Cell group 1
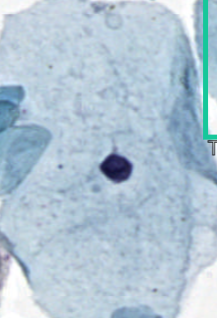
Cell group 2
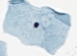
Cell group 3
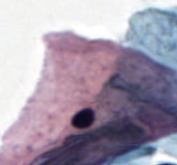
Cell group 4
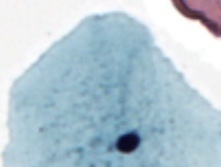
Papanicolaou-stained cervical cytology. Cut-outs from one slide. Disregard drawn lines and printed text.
Cell group 1: intermediate squamous cell(s)
Cell group 2: superficial squamous cell(s)
Cell group 3: superficial squamous cell(s)
Cell group 4: superficial squamous cell(s)